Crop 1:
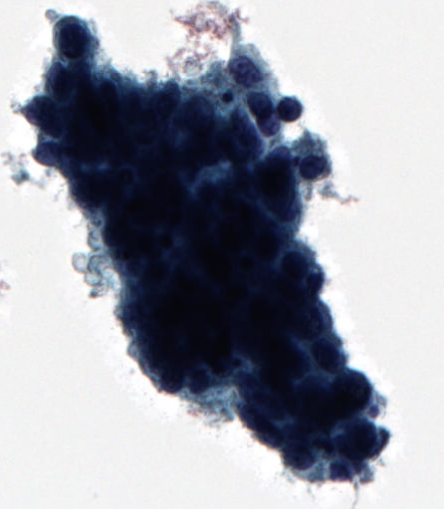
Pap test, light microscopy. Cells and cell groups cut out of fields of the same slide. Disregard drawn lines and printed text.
Interpretation: atypical glandular cells, not otherwise specified (AGC-NOS).
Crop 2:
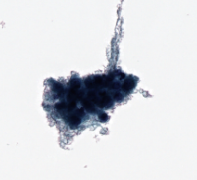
This shows atypical glandular cells, not otherwise specified (AGC-NOS).
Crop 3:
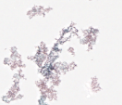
The finding here is fungal organisms morphologically consistent with Candida spp.
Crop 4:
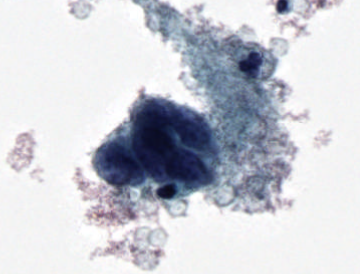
Seen here: atypical glandular cells, not otherwise specified (AGC-NOS) (category: epithelial cell abnormality, glandular).
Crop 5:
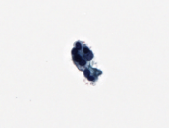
Read as endocervical cell(s).